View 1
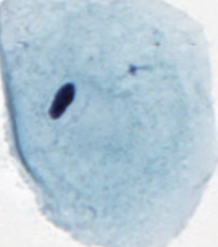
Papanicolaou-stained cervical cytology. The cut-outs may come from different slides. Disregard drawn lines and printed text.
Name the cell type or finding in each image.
Interpretation: superficial squamous cell(s).
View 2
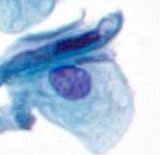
Interpretation: squamous metaplasia.
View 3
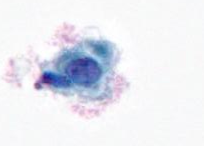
The finding here is high-grade squamous intraepithelial lesion (HSIL).
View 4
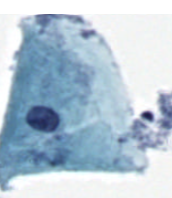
Interpretation: intermediate squamous cell(s).